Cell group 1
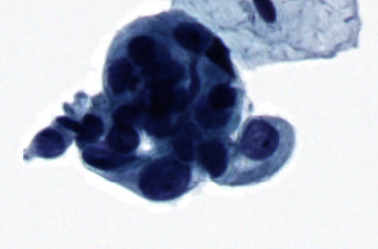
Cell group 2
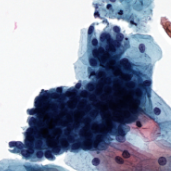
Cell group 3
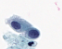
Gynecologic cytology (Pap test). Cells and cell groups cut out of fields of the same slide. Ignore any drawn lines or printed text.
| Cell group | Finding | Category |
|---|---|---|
| 1 | squamous metaplasia | non-neoplastic finding |
| 2 | squamous metaplasia | non-neoplastic finding |
| 3 | parabasal cell(s) | normal cellular component |